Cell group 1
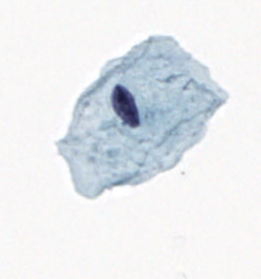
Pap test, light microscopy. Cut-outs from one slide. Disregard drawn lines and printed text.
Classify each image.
Seen here: superficial squamous cell(s) (category: normal cellular component).
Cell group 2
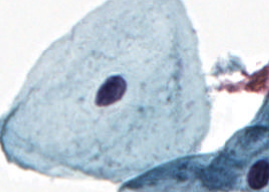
Superficial squamous cell(s). Category: normal cellular component.
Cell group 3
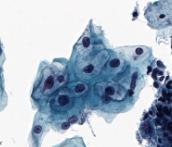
Low-grade squamous intraepithelial lesion (LSIL). Category: epithelial cell abnormality, squamous.
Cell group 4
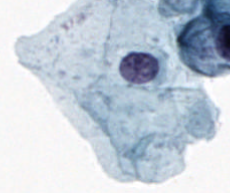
Intermediate squamous cell(s). Category: normal cellular component.
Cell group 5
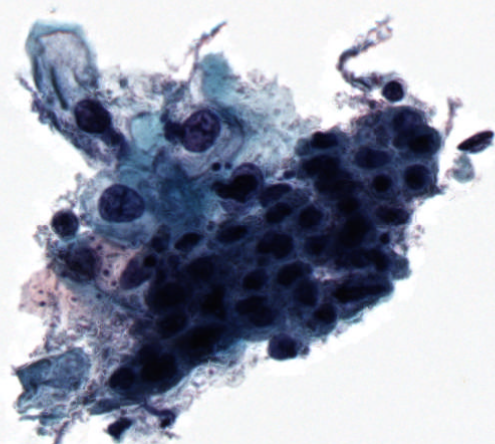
Read as high-grade squamous intraepithelial lesion (HSIL).